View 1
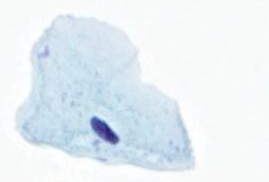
Cervical Pap test under the microscope.
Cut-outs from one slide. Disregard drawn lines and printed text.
Finding: superficial squamous cell(s)
Category: normal cellular component
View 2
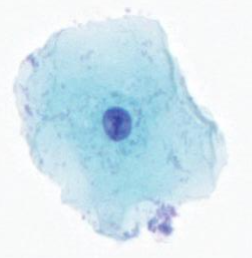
Finding: intermediate squamous cell(s)
Category: normal cellular component
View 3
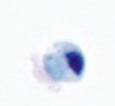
Finding: endocervical glandular cell(s)
Category: normal cellular component
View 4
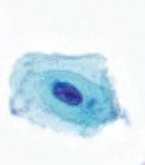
Finding: intermediate squamous cell(s)
Category: normal cellular component
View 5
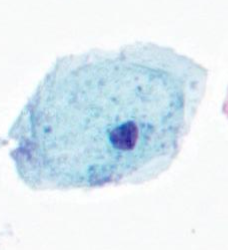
Finding: intermediate squamous cell(s)
Category: normal cellular component